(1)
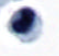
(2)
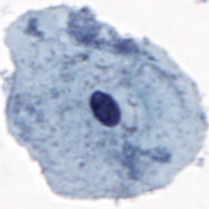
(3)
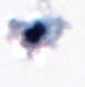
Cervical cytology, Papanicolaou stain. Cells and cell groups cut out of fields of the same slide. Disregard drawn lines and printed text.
Image 1: polymorphonuclear neutrophil(s)
Image 2: intermediate squamous cell(s)
Image 3: polymorphonuclear neutrophil(s)